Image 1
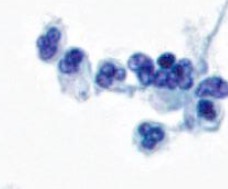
Cervical Pap test under the microscope.
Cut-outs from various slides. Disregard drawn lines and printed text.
{"finding": "neutrophil(s)"}
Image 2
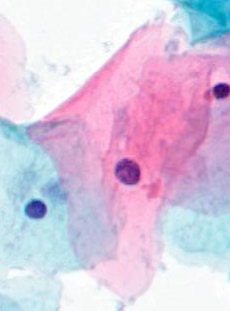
{"finding": "superficial squamous cell(s)", "category": "normal cellular component"}
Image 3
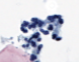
{"finding": "neutrophil(s)"}
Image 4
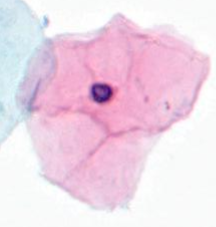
{"finding": "superficial squamous cell(s)", "category": "normal cellular component"}
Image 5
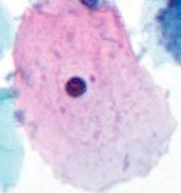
{"finding": "superficial squamous cell(s)", "category": "normal cellular component"}